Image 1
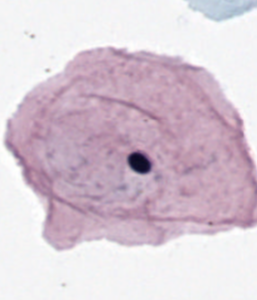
Cervical cytology, Papanicolaou stain.
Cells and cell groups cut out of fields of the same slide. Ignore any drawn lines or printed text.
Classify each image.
Read as superficial squamous cell(s).
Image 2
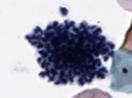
Seen here: endocervical glandular cell(s) (category: normal cellular component).
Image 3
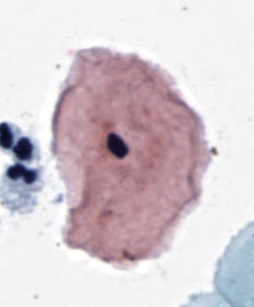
Superficial squamous cell(s).
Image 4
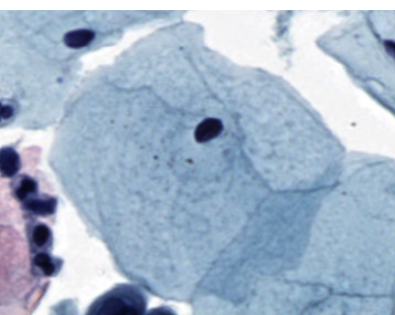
Seen here: superficial squamous cell(s) (category: normal cellular component).